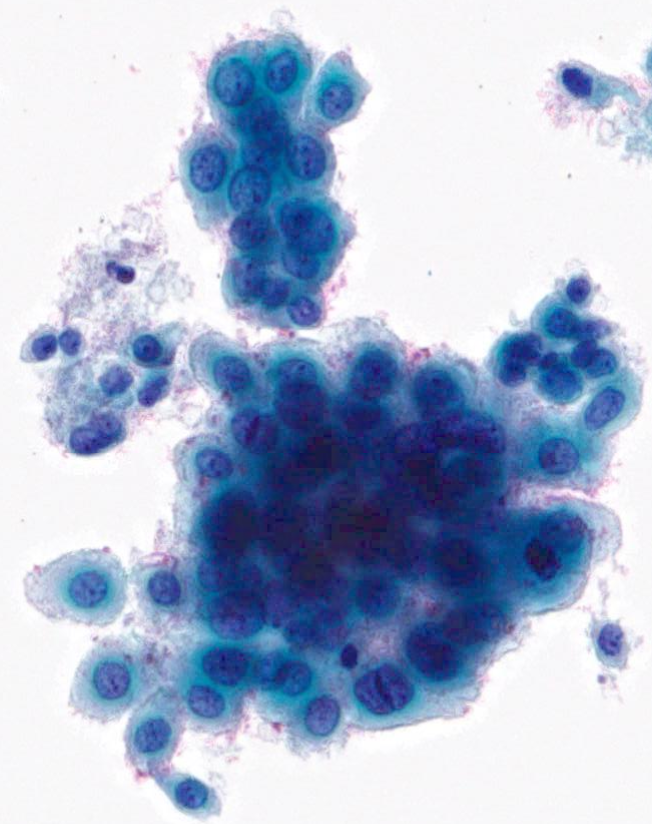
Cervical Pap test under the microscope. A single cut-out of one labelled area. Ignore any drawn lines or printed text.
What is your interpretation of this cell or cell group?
Interpretation: HSIL.